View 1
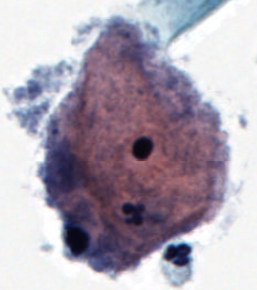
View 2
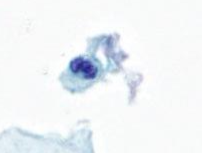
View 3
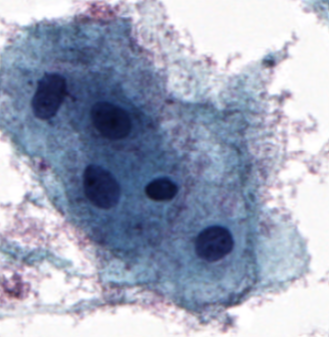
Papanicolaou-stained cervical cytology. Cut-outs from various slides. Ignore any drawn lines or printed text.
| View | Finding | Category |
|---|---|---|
| 1 | Gardnerella vaginalis (shift in flora suggestive of bacterial vaginosis) | organism |
| 2 | polymorphonuclear neutrophil(s) | - |
| 3 | parabasal cell(s) | normal cellular component |